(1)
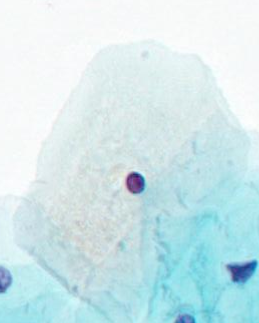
Gynecologic cytology (Pap test).
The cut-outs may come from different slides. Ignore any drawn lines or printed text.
Superficial squamous cell(s).
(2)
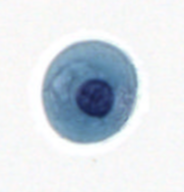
Parabasal cell(s). Category: normal cellular component.